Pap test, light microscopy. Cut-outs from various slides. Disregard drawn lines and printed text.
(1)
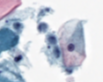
The finding here is Trichomonas vaginalis.
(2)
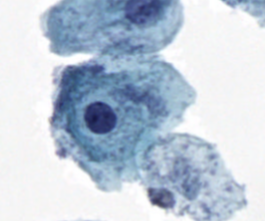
The finding here is intermediate squamous cell(s).
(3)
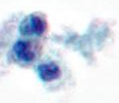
Read as neutrophil(s).
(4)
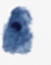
Seen here: Gardnerella vaginalis (shift in flora suggestive of bacterial vaginosis) (category: organism).
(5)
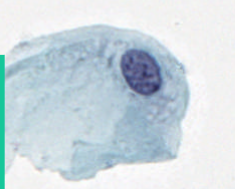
Seen here: intermediate squamous cell(s) (category: normal cellular component).
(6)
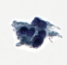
The finding here is HSIL.
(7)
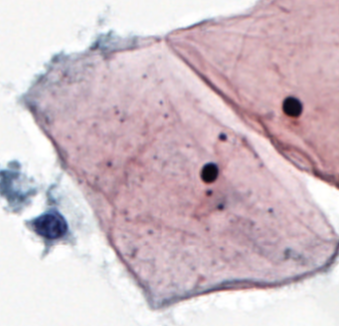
The finding here is superficial squamous cell(s).
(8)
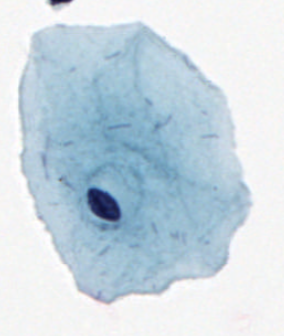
Seen here: intermediate squamous cell(s) (category: normal cellular component).